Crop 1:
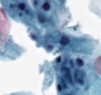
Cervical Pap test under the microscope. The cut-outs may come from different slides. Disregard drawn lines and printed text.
Finding: Trichomonas vaginalis
Category: organism
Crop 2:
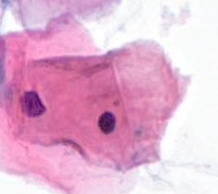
Finding: superficial squamous cell(s)
Category: normal cellular component
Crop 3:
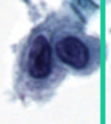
Finding: squamous metaplasia
Category: non-neoplastic finding
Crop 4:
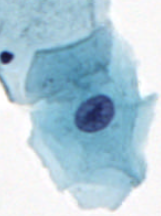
Finding: intermediate squamous cell(s)
Category: normal cellular component